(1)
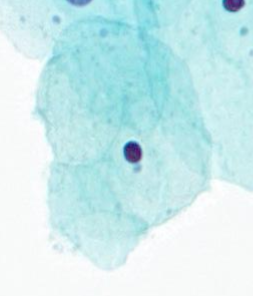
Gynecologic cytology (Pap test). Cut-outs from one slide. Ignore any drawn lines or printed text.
Interpretation: superficial squamous cell(s).
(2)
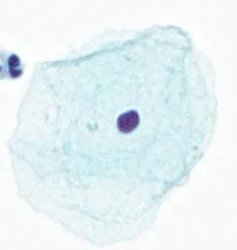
Superficial squamous cell(s). Category: normal cellular component.
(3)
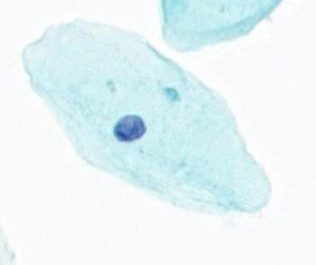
The finding here is intermediate squamous cell(s).
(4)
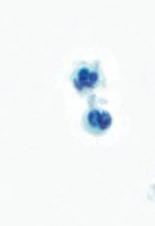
Interpretation: neutrophil(s).
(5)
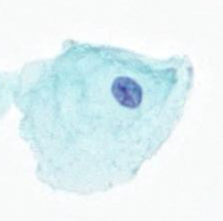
Intermediate squamous cell(s).